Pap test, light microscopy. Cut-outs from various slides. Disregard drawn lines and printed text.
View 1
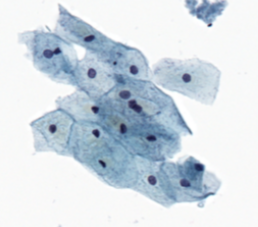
Intermediate squamous cell(s).
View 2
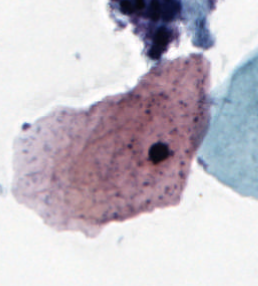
Read as superficial squamous cell(s).
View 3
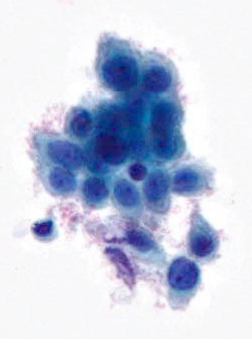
This shows high-grade squamous intraepithelial lesion (HSIL).
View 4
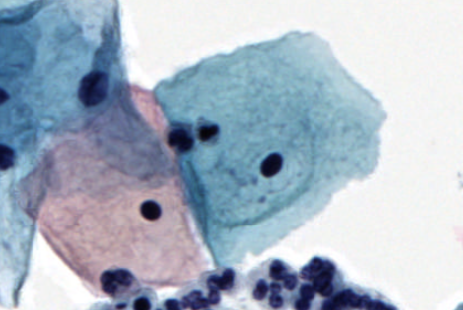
Seen here: superficial squamous cell(s) (category: normal cellular component).
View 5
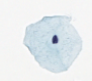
Read as intermediate squamous cell(s).
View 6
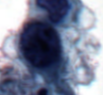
Read as endocervical cells with repair.
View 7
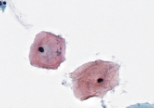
This shows superficial squamous cell(s).
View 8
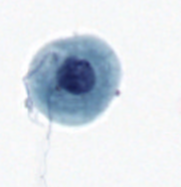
Squamous metaplasia. Category: non-neoplastic finding.